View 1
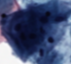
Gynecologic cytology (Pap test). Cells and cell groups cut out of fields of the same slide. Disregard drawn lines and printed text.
{"finding": "Gardnerella vaginalis", "category": "organism"}
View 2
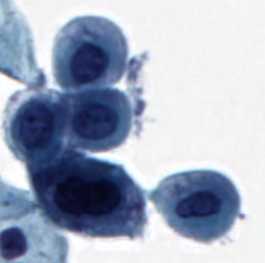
{"finding": "squamous metaplasia", "category": "non-neoplastic finding"}
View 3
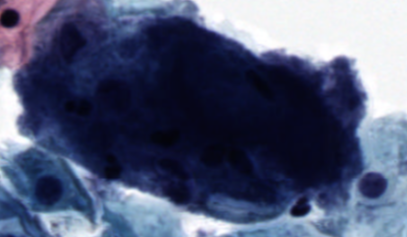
{"finding": "Gardnerella vaginalis", "category": "organism"}
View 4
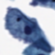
{"finding": "Gardnerella vaginalis", "category": "organism"}
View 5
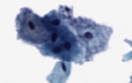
{"finding": "Gardnerella vaginalis", "category": "organism"}
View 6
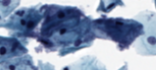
{"finding": "Gardnerella vaginalis", "category": "organism"}